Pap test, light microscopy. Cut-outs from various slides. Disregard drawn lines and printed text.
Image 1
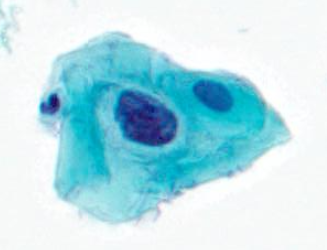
This shows LSIL.
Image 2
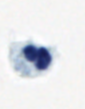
The finding here is neutrophil(s).
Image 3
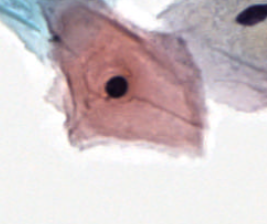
Superficial squamous cell(s).
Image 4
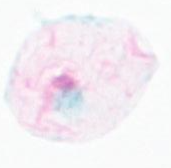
Intermediate squamous cell(s). Category: normal cellular component.
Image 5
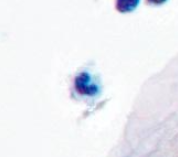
Neutrophil(s).
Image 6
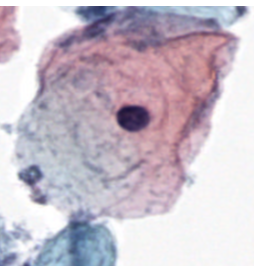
Superficial squamous cell(s).